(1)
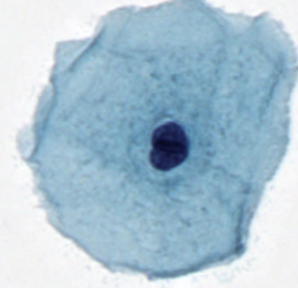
Papanicolaou-stained cervical cytology.
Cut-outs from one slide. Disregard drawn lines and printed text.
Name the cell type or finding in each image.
Seen here: intermediate squamous cell(s) (category: normal cellular component).
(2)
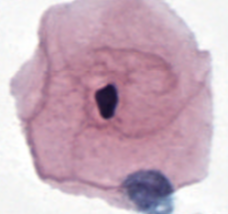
Interpretation: superficial squamous cell(s).
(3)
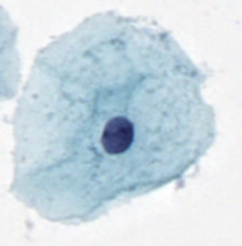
Intermediate squamous cell(s). Category: normal cellular component.
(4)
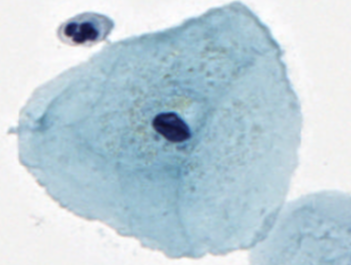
This shows intermediate squamous cell(s).
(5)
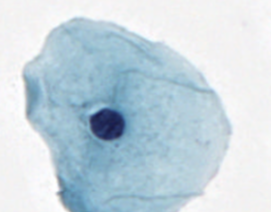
This shows intermediate squamous cell(s).
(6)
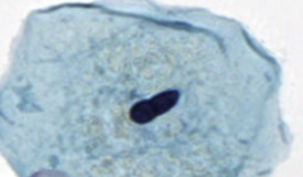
Read as superficial squamous cell(s).